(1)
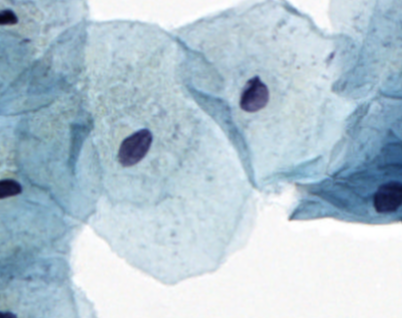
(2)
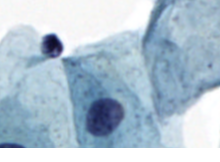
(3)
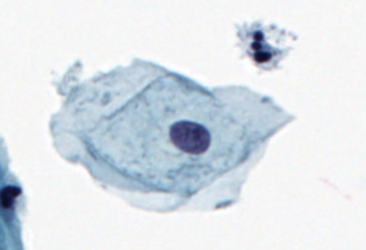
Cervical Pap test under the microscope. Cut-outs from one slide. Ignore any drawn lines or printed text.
Image 1: intermediate squamous cell(s)
Image 2: intermediate squamous cell(s)
Image 3: intermediate squamous cell(s)